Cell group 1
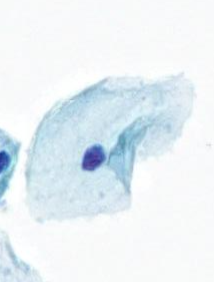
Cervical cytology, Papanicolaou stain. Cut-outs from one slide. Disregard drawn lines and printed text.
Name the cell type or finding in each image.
The finding here is superficial squamous cell(s).
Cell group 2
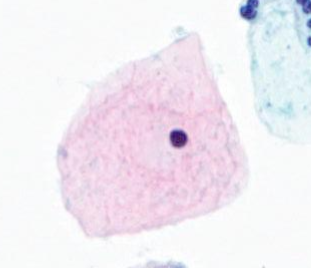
The finding here is superficial squamous cell(s).
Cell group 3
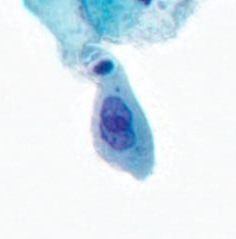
Interpretation: ASC-H.
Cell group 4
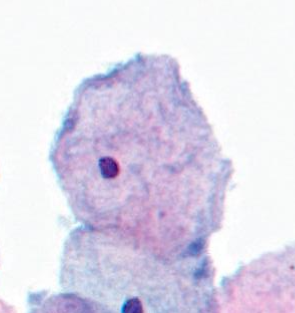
Gardnerella vaginalis (shift in flora suggestive of bacterial vaginosis).